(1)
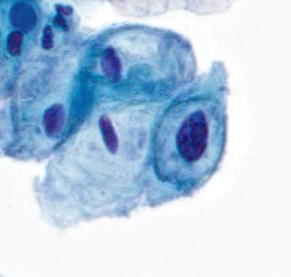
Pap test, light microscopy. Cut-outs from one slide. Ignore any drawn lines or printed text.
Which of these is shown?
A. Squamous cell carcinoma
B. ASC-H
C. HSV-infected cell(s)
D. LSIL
D. LSIL
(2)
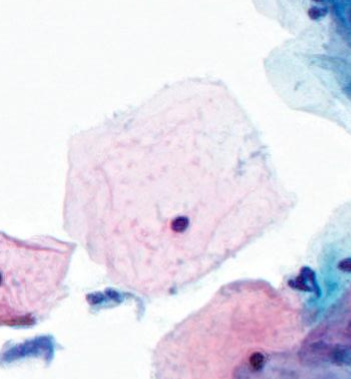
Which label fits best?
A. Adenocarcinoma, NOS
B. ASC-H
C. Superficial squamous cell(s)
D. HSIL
C. Superficial squamous cell(s)